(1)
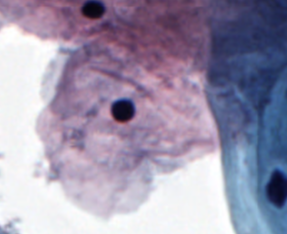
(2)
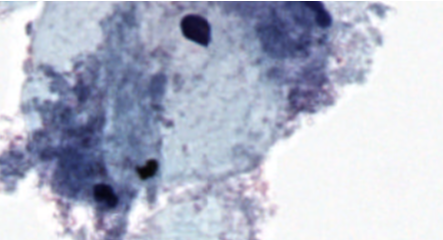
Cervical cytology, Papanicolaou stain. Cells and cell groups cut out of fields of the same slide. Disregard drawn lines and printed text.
Image 1: superficial squamous cell(s)
Image 2: shift in flora suggestive of bacterial vaginosis